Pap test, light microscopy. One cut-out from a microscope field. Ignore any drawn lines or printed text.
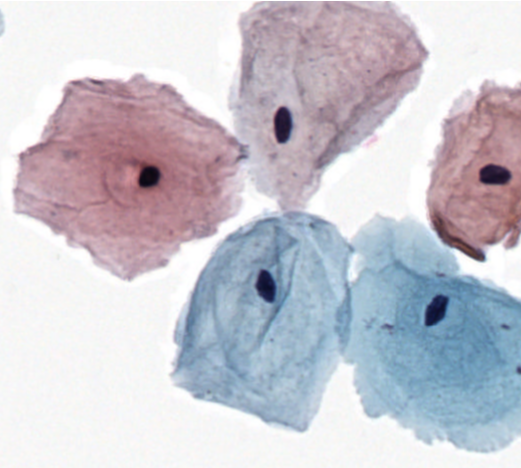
{"finding": "superficial squamous cell(s)", "category": "normal cellular component"}